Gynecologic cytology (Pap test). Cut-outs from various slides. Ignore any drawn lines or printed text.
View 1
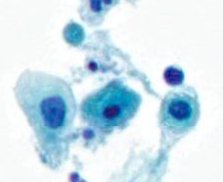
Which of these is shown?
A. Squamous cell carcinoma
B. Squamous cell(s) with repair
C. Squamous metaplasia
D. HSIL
C. Squamous metaplasia
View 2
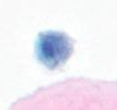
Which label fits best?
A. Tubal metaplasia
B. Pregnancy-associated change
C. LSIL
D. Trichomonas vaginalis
D. Trichomonas vaginalis